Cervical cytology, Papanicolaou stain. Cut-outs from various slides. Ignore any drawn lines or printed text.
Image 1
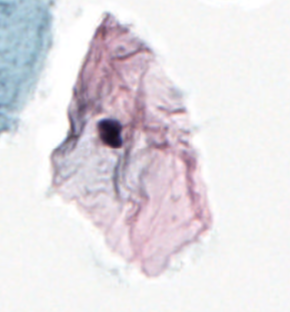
Finding: superficial squamous cell(s)
Category: normal cellular component
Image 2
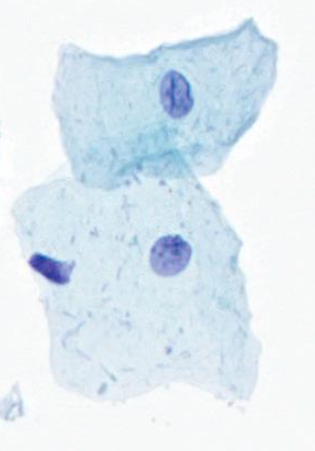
Finding: intermediate squamous cell(s)
Category: normal cellular component
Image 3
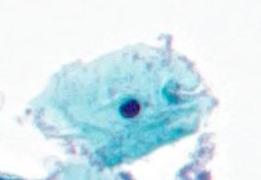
Finding: superficial squamous cell(s)
Category: normal cellular component
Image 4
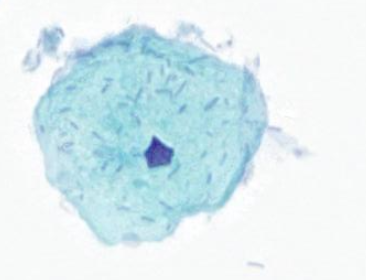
Finding: intermediate squamous cell(s)
Category: normal cellular component
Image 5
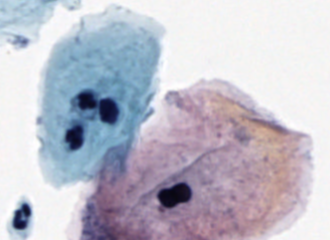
Finding: superficial squamous cell(s)
Category: normal cellular component
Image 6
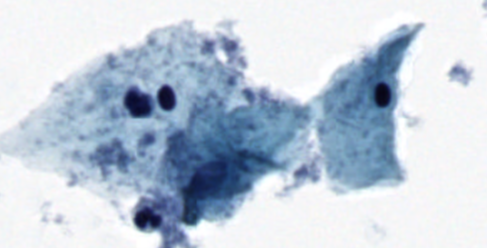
Finding: Gardnerella vaginalis
Category: organism
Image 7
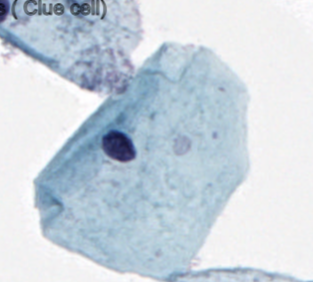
Finding: intermediate squamous cell(s)
Category: normal cellular component
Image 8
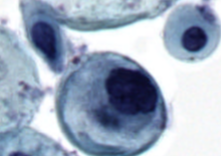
Finding: HSIL
Category: epithelial cell abnormality, squamous